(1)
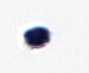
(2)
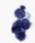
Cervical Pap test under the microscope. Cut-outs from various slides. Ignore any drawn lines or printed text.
Image 1: lymphocyte(s)
Image 2: HSIL